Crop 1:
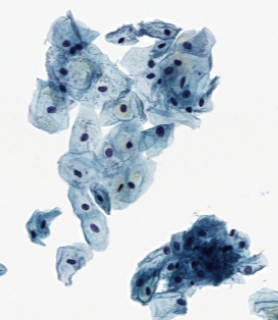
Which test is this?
Pap test, light microscopy.
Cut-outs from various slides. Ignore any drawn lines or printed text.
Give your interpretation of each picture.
Intermediate squamous cell(s).
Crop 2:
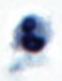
This shows neutrophil(s).
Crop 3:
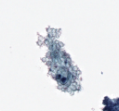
Interpretation: fungal organisms morphologically consistent with Candida spp.
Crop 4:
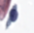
Interpretation: endocervical glandular cell(s).
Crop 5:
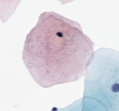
Seen here: superficial squamous cell(s) (category: normal cellular component).